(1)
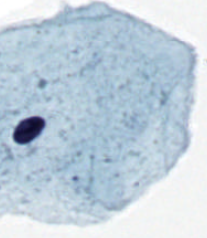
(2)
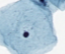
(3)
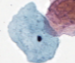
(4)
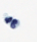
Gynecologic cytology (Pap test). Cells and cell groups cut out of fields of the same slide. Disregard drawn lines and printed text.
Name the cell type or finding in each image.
Image 1: superficial squamous cell(s)
Image 2: superficial squamous cell(s)
Image 3: superficial squamous cell(s)
Image 4: polymorphonuclear neutrophil(s)